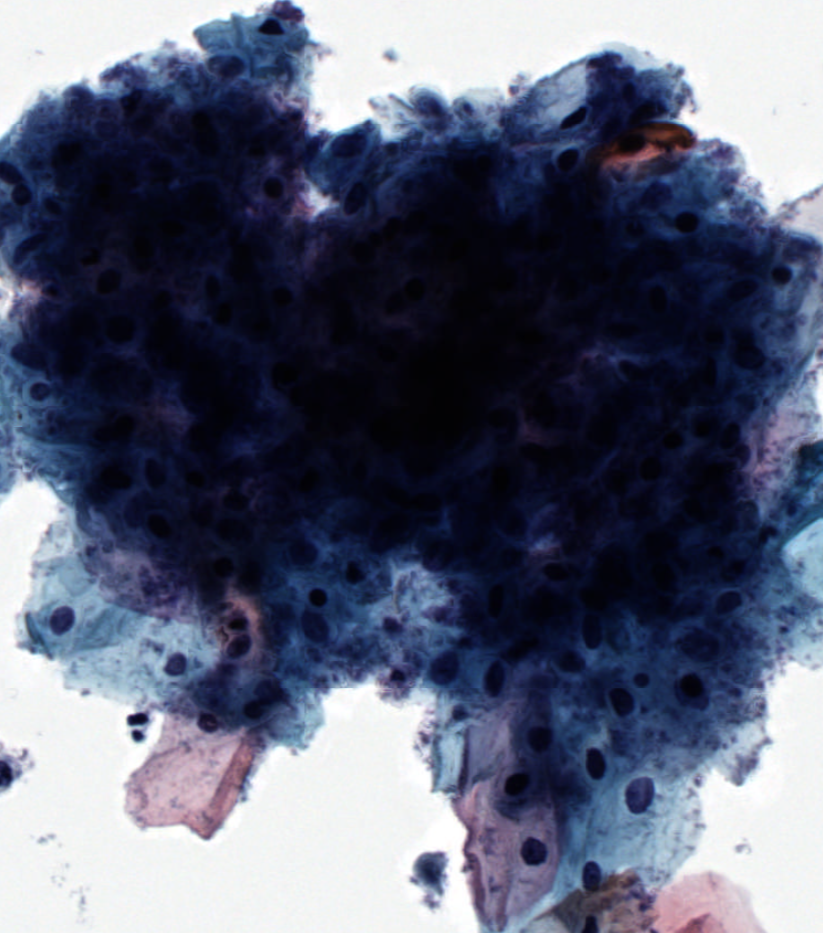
Cervical cytology, Papanicolaou stain.
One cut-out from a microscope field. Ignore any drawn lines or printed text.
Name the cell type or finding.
Read as Gardnerella vaginalis (shift in flora suggestive of bacterial vaginosis).